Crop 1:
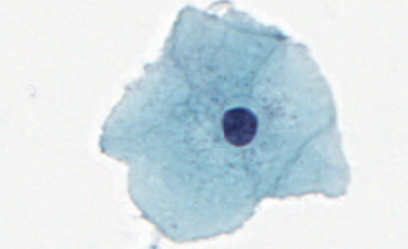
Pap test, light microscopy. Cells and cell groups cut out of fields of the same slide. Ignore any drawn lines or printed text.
Interpretation: intermediate squamous cell(s).
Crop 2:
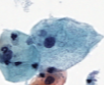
Intermediate squamous cell(s). Category: normal cellular component.
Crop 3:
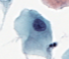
This shows intermediate squamous cell(s).
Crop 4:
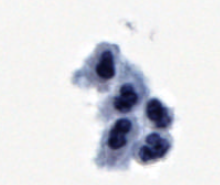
Read as polymorphonuclear neutrophil(s).